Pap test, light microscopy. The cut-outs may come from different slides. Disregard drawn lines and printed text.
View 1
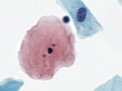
Superficial squamous cell(s).
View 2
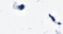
Polymorphonuclear neutrophil(s).
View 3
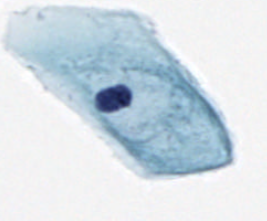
Interpretation: intermediate squamous cell(s).
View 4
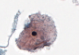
Read as superficial squamous cell(s).
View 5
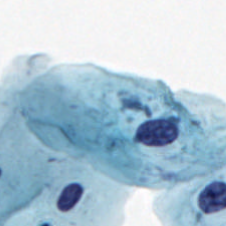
Seen here: intermediate squamous cell(s) (category: normal cellular component).